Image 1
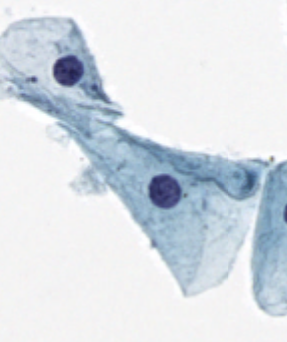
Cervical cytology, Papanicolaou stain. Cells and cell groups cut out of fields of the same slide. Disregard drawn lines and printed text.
{"finding": "intermediate squamous cell(s)", "category": "normal cellular component"}
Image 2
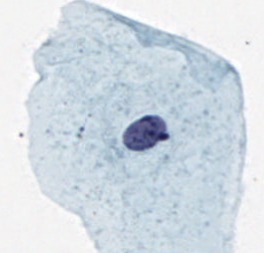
{"finding": "intermediate squamous cell(s)", "category": "normal cellular component"}
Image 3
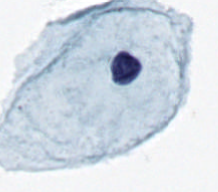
{"finding": "intermediate squamous cell(s)", "category": "normal cellular component"}
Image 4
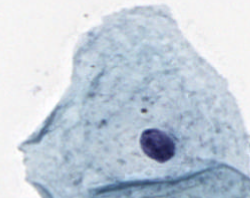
{"finding": "intermediate squamous cell(s)", "category": "normal cellular component"}